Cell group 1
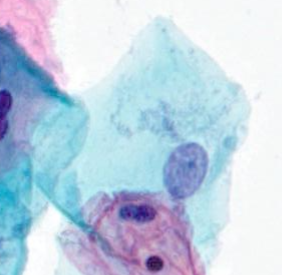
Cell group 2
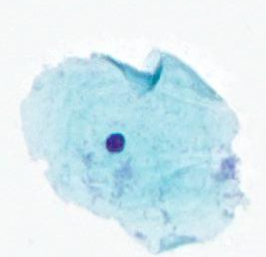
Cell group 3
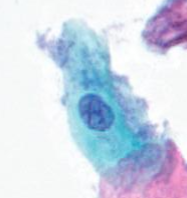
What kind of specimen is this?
Pap test, light microscopy.
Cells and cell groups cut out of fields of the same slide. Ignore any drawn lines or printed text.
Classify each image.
Cell group 1: intermediate squamous cell(s)
Cell group 2: superficial squamous cell(s)
Cell group 3: squamous metaplasia